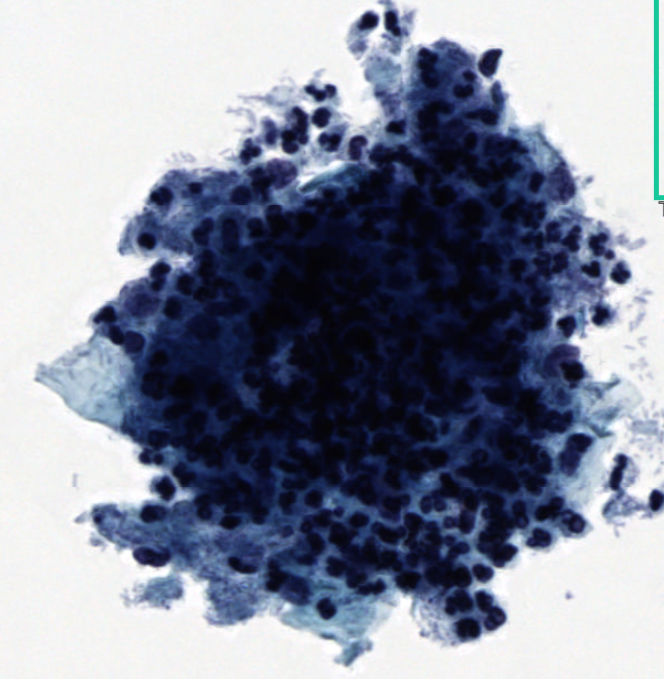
Papanicolaou-stained cervical cytology.
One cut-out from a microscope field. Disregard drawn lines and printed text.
Interpretation: polymorphonuclear neutrophil(s).